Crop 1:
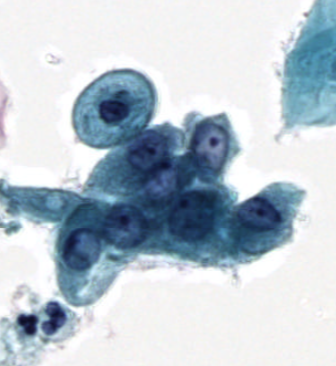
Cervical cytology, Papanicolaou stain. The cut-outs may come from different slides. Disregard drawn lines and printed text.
The finding here is endocervical glandular cell(s).
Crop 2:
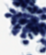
Read as neutrophil(s).
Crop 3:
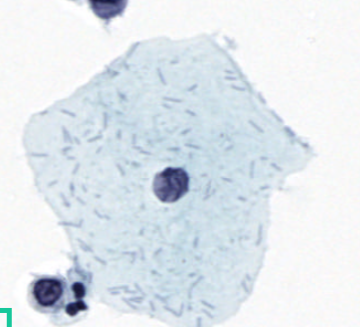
The finding here is intermediate squamous cell(s).